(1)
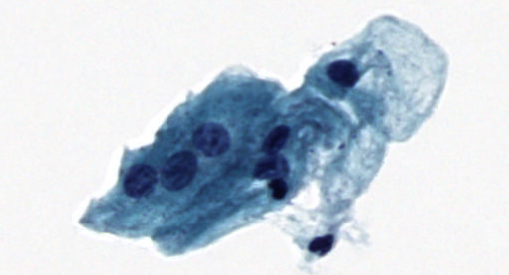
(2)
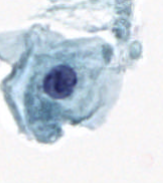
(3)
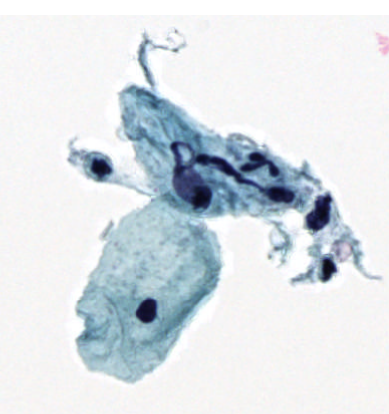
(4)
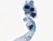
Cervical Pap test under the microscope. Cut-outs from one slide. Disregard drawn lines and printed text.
Image 1: intermediate squamous cell(s)
Image 2: intermediate squamous cell(s)
Image 3: intermediate squamous cell(s)
Image 4: neutrophil(s)